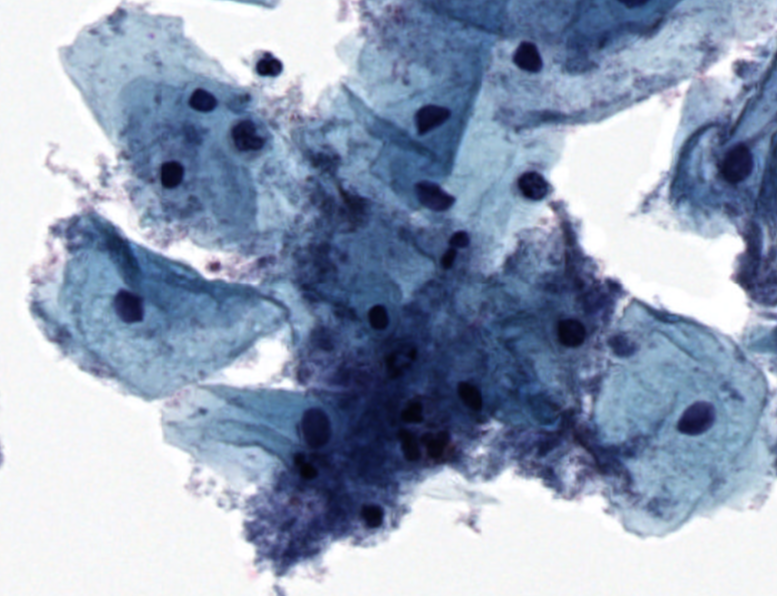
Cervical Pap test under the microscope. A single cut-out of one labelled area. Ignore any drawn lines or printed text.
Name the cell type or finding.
Gardnerella vaginalis. Category: organism.